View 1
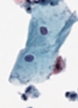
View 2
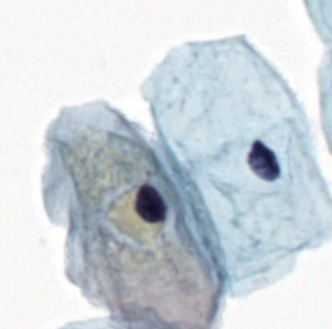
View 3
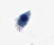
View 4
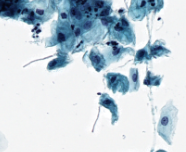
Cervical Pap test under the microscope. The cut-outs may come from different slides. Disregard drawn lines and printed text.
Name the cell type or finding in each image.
View 1: intermediate squamous cell(s)
View 2: intermediate squamous cell(s)
View 3: squamous metaplasia
View 4: Candida spp.